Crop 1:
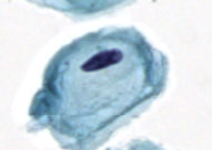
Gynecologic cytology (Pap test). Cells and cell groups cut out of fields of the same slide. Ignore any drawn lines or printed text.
{"finding": "intermediate squamous cell(s)", "category": "normal cellular component"}
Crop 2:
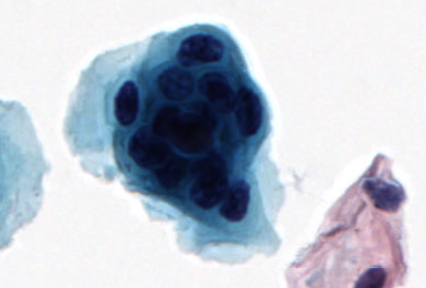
{"finding": "ASC-US", "category": "epithelial cell abnormality, squamous"}
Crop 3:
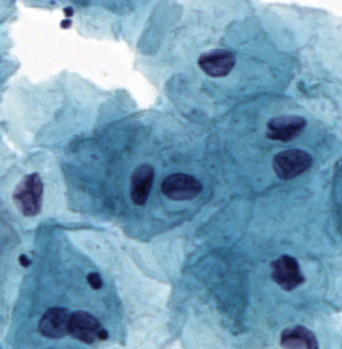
{"finding": "intermediate squamous cell(s)", "category": "normal cellular component"}
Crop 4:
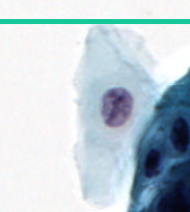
{"finding": "intermediate squamous cell(s)", "category": "normal cellular component"}
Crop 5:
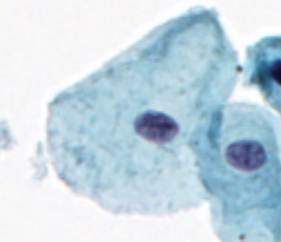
{"finding": "intermediate squamous cell(s)", "category": "normal cellular component"}
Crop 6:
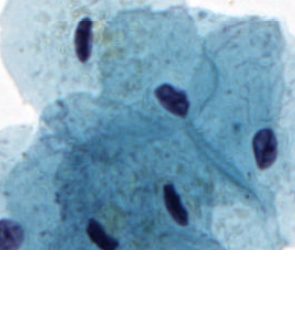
{"finding": "superficial squamous cell(s)", "category": "normal cellular component"}